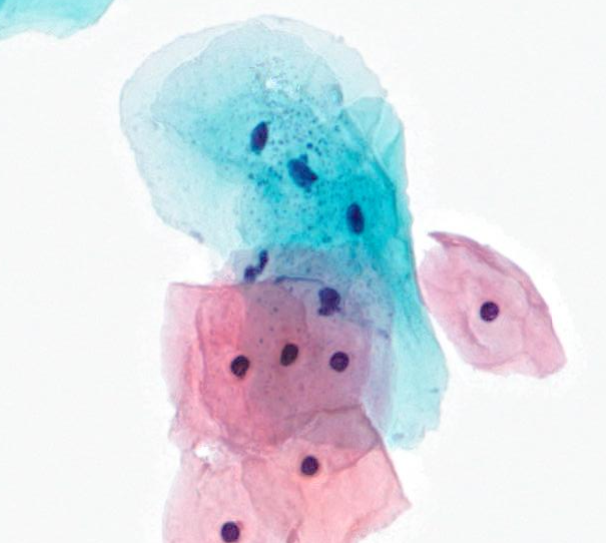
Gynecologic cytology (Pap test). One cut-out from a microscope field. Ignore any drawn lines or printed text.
This shows superficial squamous cell(s).